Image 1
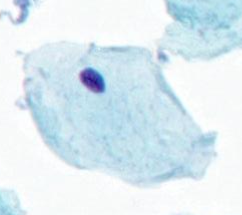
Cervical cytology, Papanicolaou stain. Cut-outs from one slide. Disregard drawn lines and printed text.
Superficial squamous cell(s).
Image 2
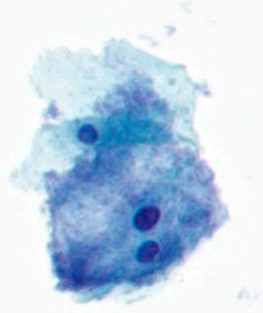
This shows shift in flora suggestive of bacterial vaginosis.
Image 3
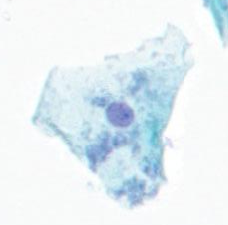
Shift in flora suggestive of bacterial vaginosis.
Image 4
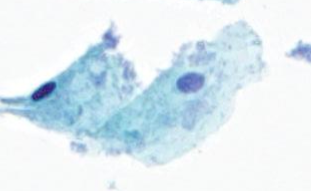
Read as shift in flora suggestive of bacterial vaginosis.
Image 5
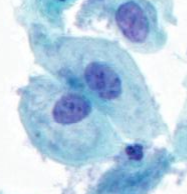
Read as squamous metaplasia.
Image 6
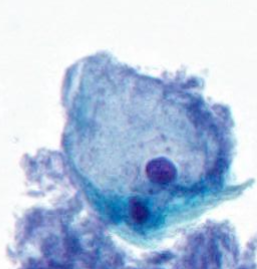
Interpretation: shift in flora suggestive of bacterial vaginosis.
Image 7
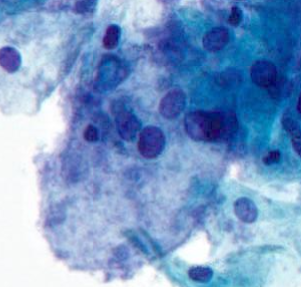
Shift in flora suggestive of bacterial vaginosis. Category: organism.
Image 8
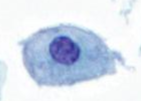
Squamous metaplasia.